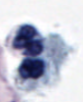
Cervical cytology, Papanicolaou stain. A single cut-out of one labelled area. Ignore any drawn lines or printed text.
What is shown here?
Polymorphonuclear neutrophil(s).